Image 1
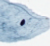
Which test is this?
Papanicolaou-stained cervical cytology.
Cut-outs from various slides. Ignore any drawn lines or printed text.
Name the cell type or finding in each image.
The finding here is superficial squamous cell(s).
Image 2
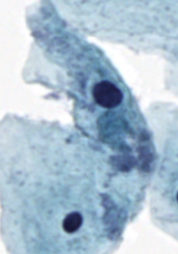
Seen here: superficial squamous cell(s) (category: normal cellular component).
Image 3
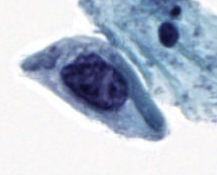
Interpretation: high-grade squamous intraepithelial lesion (HSIL).